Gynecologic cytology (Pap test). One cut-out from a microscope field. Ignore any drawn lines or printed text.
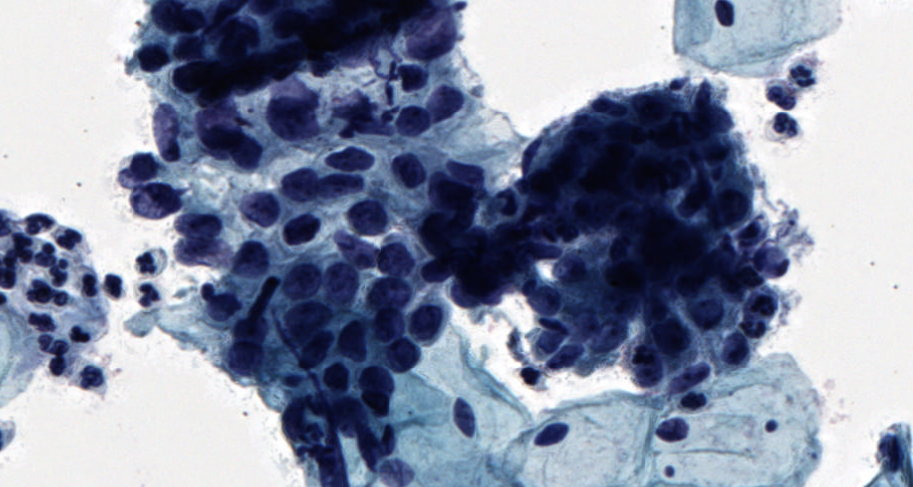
{"finding": "endocervical cell(s)", "category": "normal cellular component"}